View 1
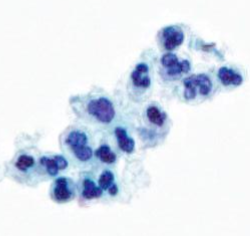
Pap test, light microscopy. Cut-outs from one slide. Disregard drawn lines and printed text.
{"finding": "neutrophil(s)"}
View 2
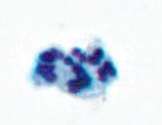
{"finding": "neutrophil(s)"}
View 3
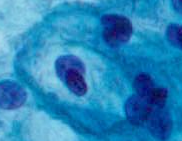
{"finding": "LSIL", "category": "epithelial cell abnormality, squamous"}
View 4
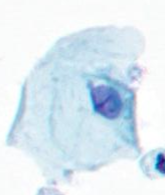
{"finding": "intermediate squamous cell(s)", "category": "normal cellular component"}